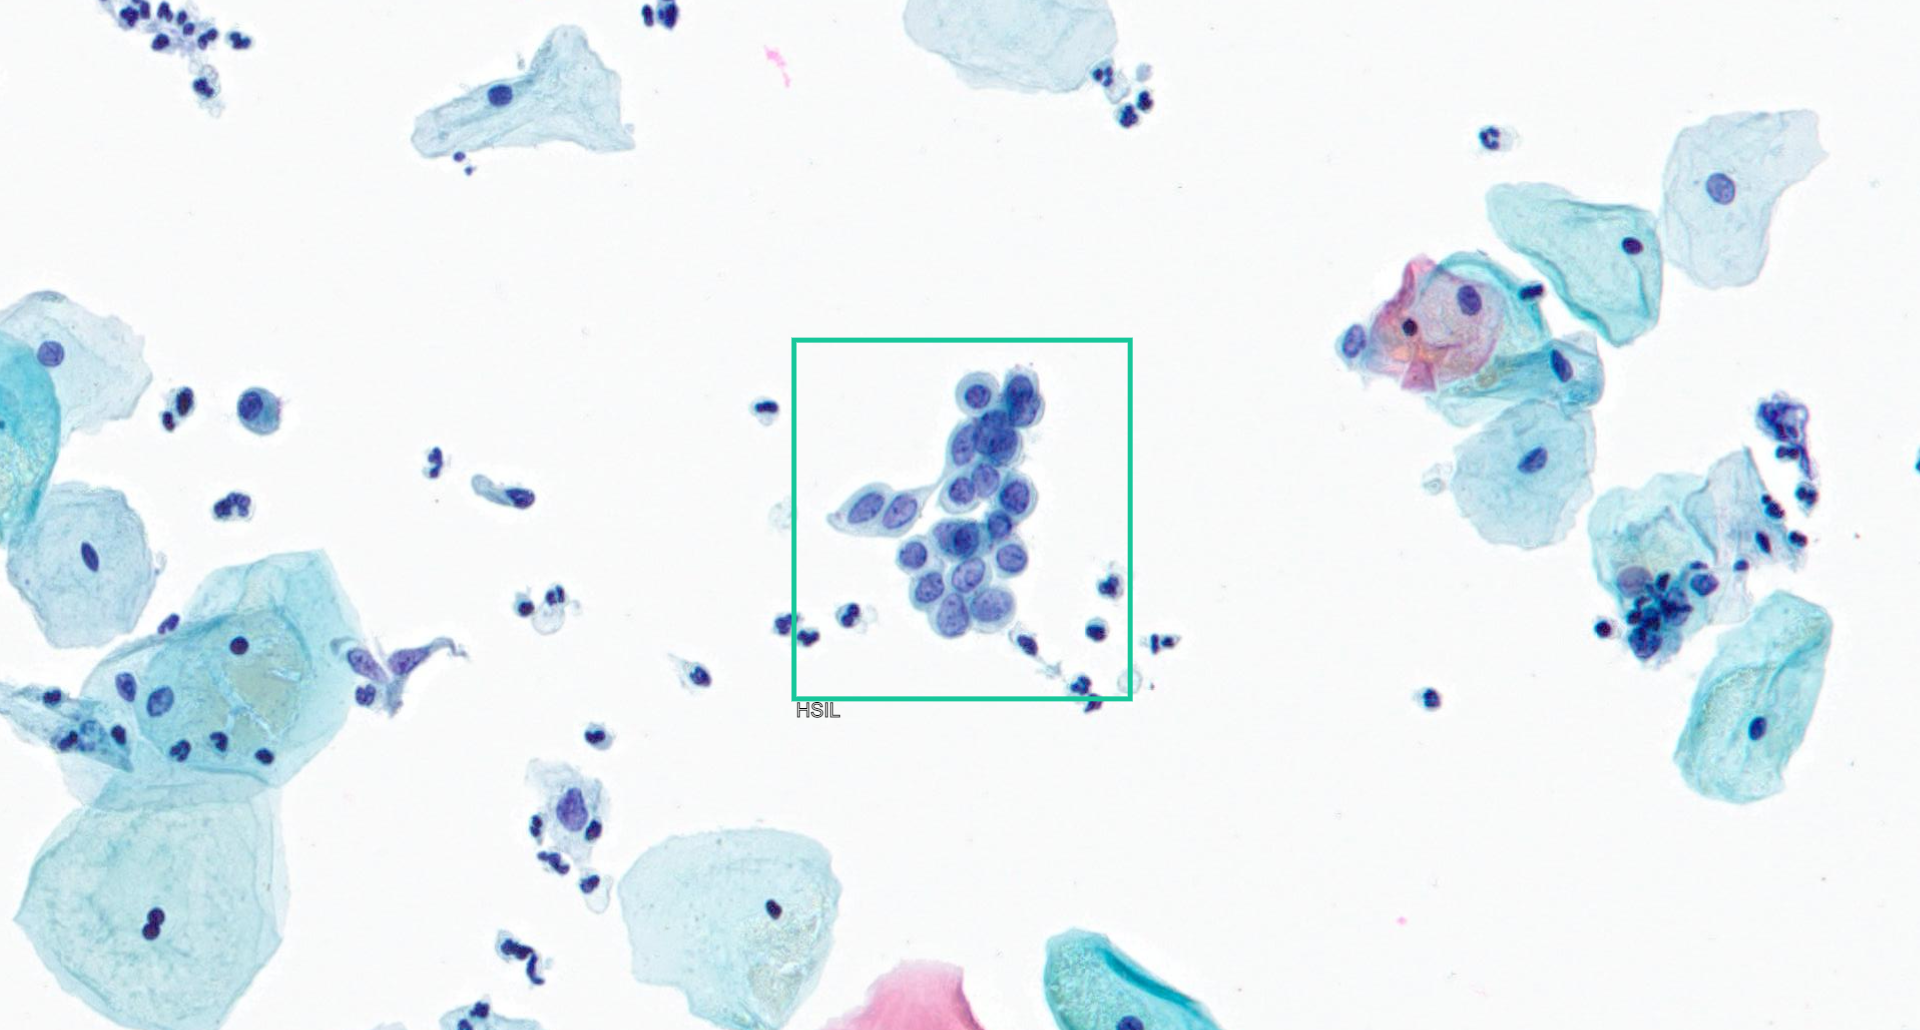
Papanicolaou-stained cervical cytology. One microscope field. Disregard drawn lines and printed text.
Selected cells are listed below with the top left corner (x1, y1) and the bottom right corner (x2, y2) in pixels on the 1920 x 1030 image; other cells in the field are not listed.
1. Low-grade squamous intraepithelial lesion (LSIL): x1=498, y1=706, x2=668, y2=904
2. HSIL: x1=794, y1=340, x2=1130, y2=699